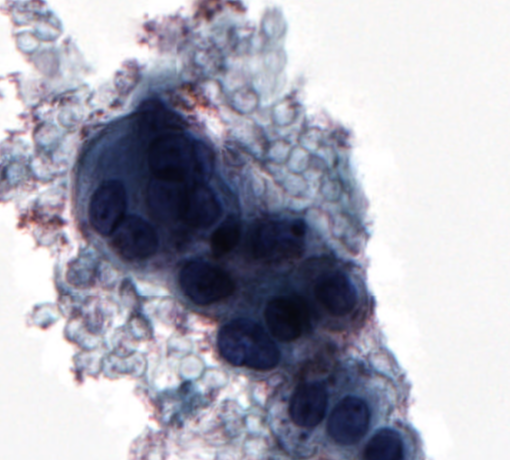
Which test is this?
Gynecologic cytology (Pap test).
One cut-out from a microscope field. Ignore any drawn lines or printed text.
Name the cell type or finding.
Read as squamous cell carcinoma (SCC).